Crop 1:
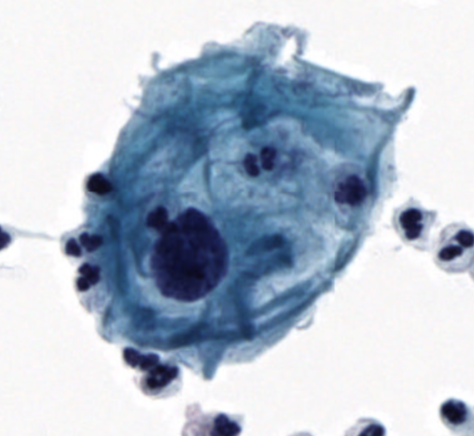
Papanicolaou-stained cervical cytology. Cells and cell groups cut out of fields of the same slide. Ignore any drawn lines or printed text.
{"finding": "LSIL", "category": "epithelial cell abnormality, squamous"}
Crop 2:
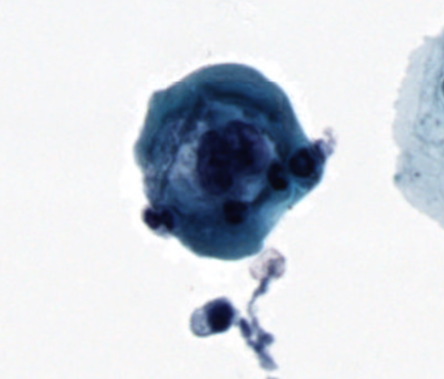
{"finding": "ASC-US", "category": "epithelial cell abnormality, squamous"}